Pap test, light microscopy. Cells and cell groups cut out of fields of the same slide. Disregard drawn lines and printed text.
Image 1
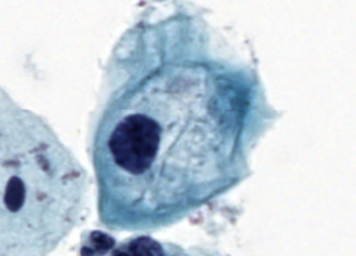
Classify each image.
Read as atypical squamous cells of undetermined significance (ASC-US).
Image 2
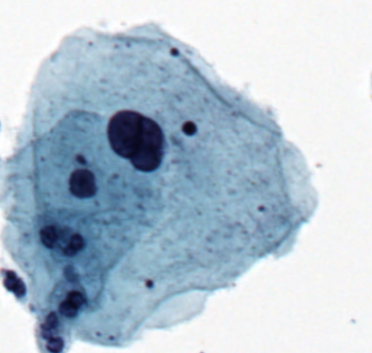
Read as atypical squamous cells of undetermined significance (ASC-US).
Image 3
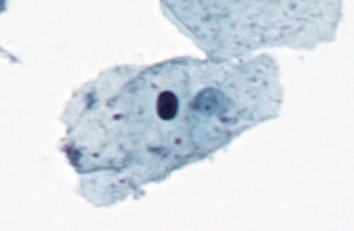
Superficial squamous cell(s). Category: normal cellular component.
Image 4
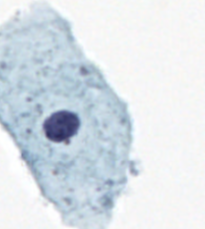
Intermediate squamous cell(s). Category: normal cellular component.